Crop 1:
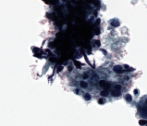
Pap test, light microscopy.
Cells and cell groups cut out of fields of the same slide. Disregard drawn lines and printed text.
Seen here: HSIL (category: epithelial cell abnormality, squamous).
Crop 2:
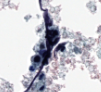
This shows HSIL.
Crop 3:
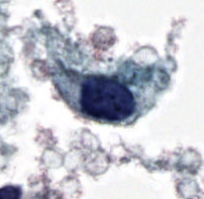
Seen here: HSIL (category: epithelial cell abnormality, squamous).
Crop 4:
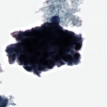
Interpretation: HSIL.
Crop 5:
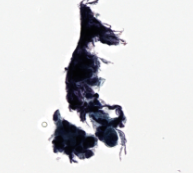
This shows HSIL.
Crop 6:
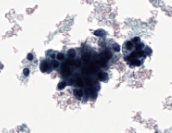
HSIL.